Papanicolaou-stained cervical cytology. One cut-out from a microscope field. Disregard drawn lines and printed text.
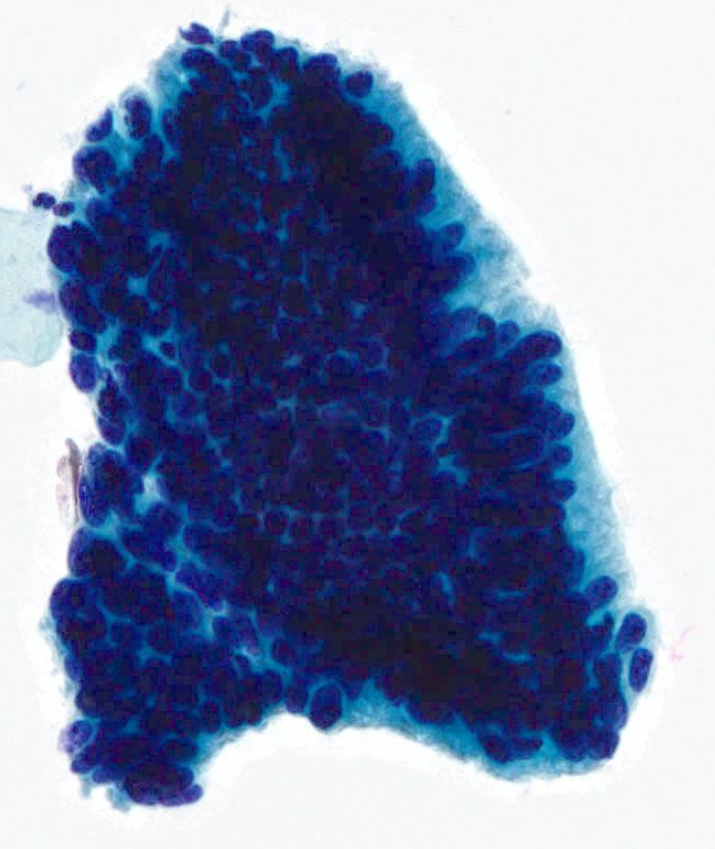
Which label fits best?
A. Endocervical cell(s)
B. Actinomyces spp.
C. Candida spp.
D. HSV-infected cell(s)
A. Endocervical cell(s)